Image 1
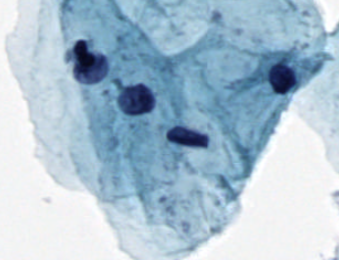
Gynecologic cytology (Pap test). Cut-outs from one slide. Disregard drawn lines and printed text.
This shows intermediate squamous cell(s).
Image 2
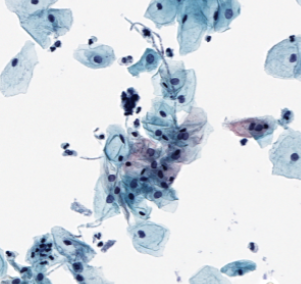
Interpretation: fungal organisms morphologically consistent with Candida spp.
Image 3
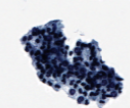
Interpretation: polymorphonuclear neutrophil(s).
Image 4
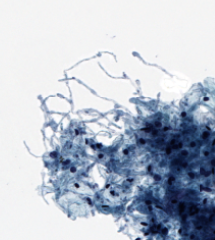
Read as fungal organisms morphologically consistent with Candida spp.
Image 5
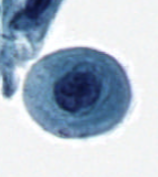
Parabasal cell(s). Category: normal cellular component.
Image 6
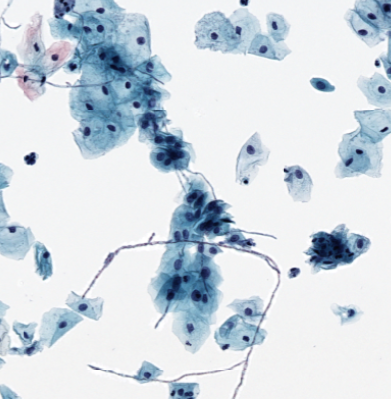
Fungal organisms morphologically consistent with Candida spp. Category: organism.